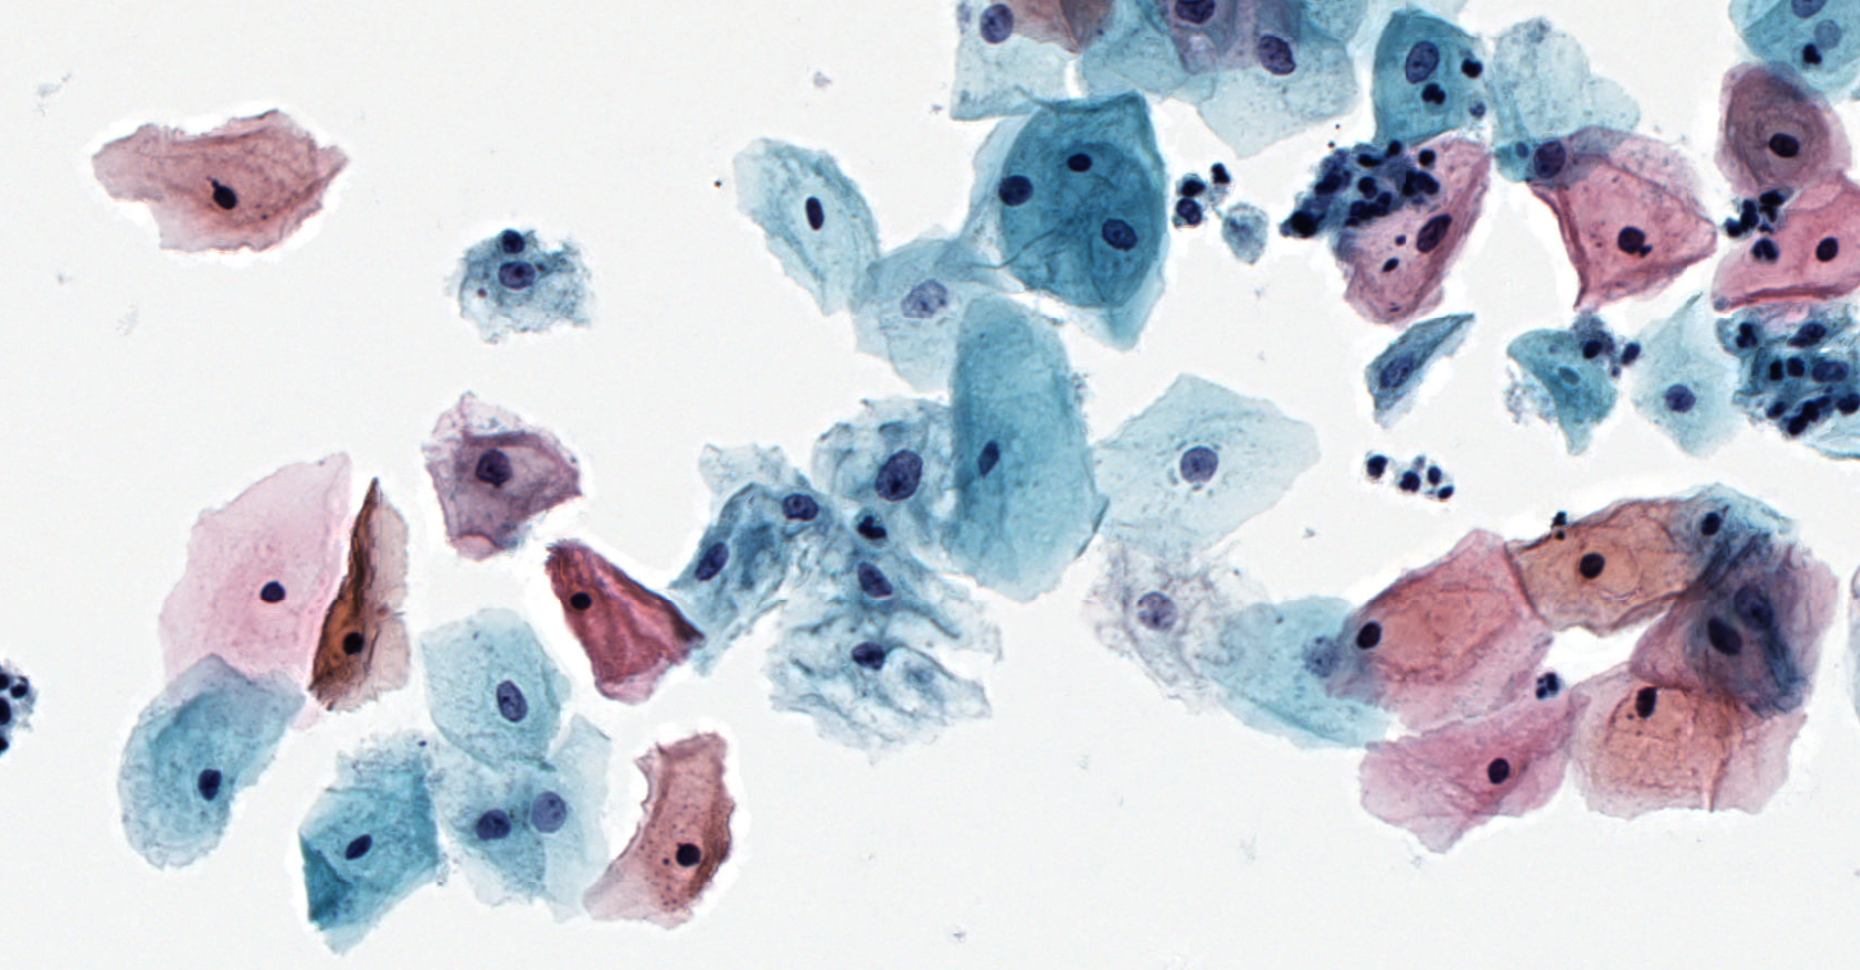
Cervical Pap test under the microscope.
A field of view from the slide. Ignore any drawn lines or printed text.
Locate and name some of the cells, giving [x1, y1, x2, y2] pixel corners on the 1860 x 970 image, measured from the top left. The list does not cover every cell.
1. Intermediate squamous cell(s): [378, 577, 636, 821]
2. Squamous cell(s) with repair: [731, 298, 1068, 635]